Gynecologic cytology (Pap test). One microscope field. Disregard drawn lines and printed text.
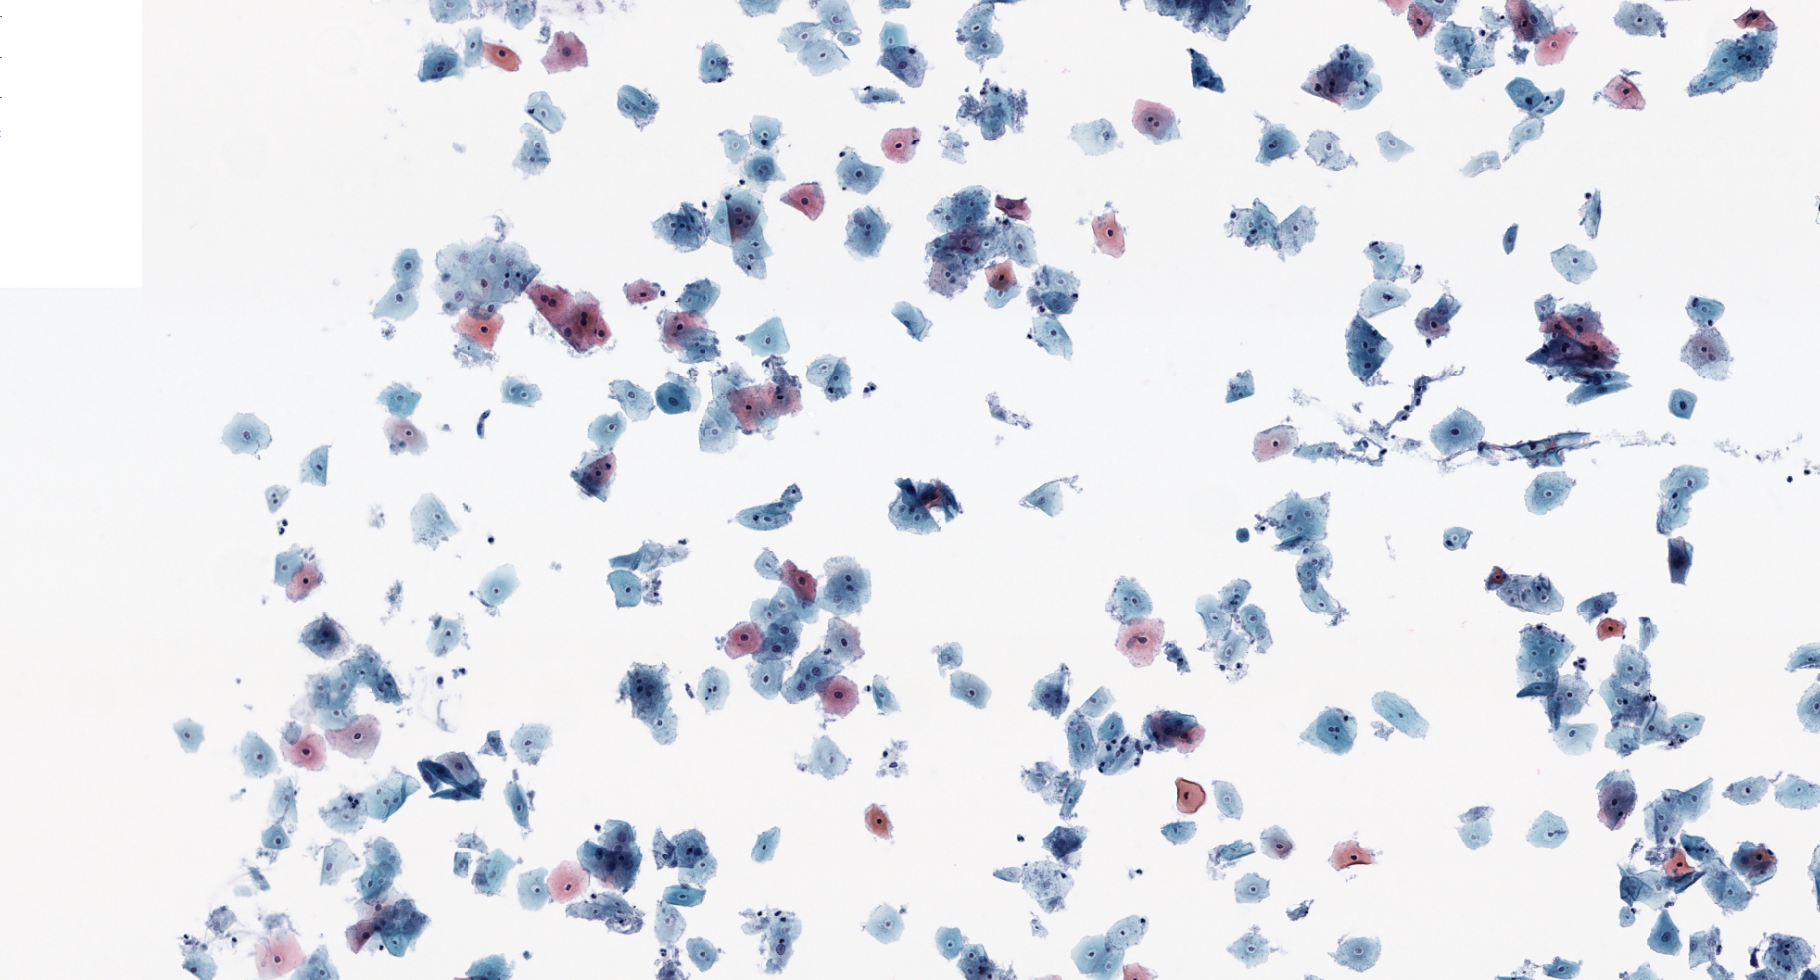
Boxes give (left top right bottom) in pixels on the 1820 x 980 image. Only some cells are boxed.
- (346 442 519 586): squamous cell(s) with a perinuclear halo
- (847 89 958 190): squamous cell(s) with a perinuclear halo
- (1453 755 1643 916): squamous cell(s) with a perinuclear halo
- (1466 419 1633 570): squamous cell(s) with a perinuclear halo